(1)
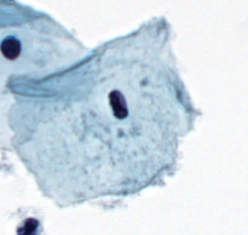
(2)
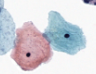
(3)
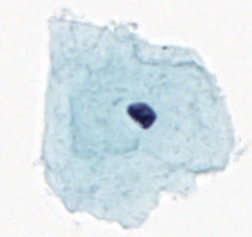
Pap test, light microscopy.
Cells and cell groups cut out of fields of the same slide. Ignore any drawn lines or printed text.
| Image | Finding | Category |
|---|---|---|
| 1 | superficial squamous cell(s) | normal cellular component |
| 2 | superficial squamous cell(s) | normal cellular component |
| 3 | superficial squamous cell(s) | normal cellular component |